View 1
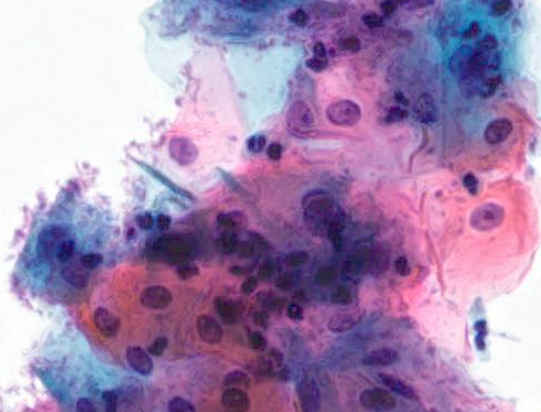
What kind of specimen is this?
Pap test, light microscopy.
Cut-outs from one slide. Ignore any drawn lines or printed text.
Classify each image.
Interpretation: keratotic change.
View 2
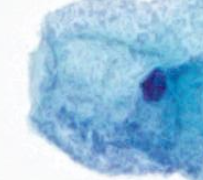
Seen here: shift in flora suggestive of bacterial vaginosis (category: organism).
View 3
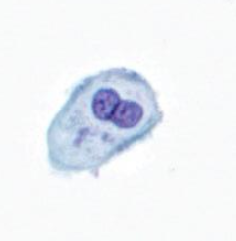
Interpretation: ASC-US.
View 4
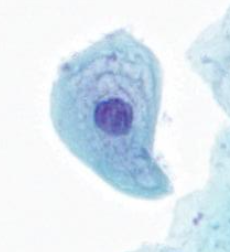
Read as squamous metaplasia.
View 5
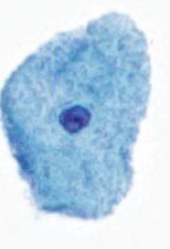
Interpretation: shift in flora suggestive of bacterial vaginosis.